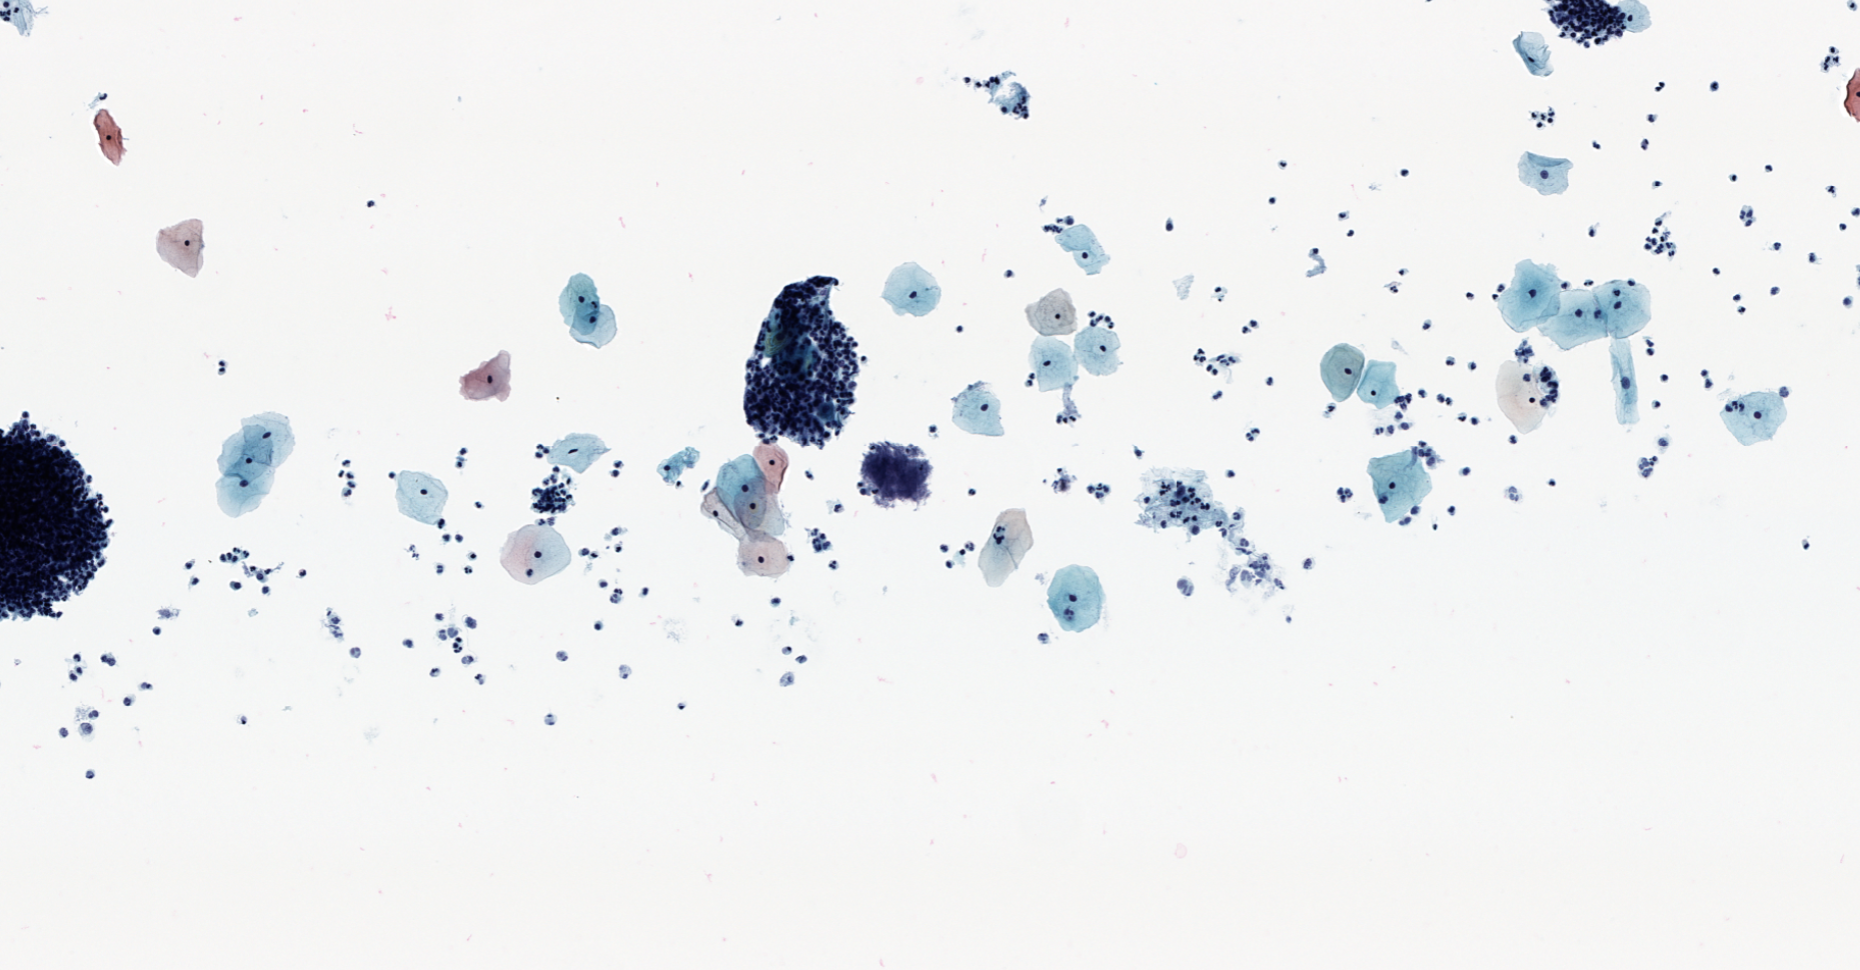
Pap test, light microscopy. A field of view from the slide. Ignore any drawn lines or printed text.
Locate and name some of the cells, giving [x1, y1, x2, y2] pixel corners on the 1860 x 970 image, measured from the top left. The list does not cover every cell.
- [852, 427, 955, 536]: Actinomyces spp.